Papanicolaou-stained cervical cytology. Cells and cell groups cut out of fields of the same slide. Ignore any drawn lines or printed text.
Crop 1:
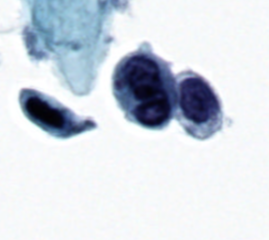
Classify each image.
Read as HSIL.
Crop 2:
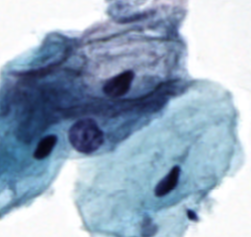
Seen here: intermediate squamous cell(s) (category: normal cellular component).